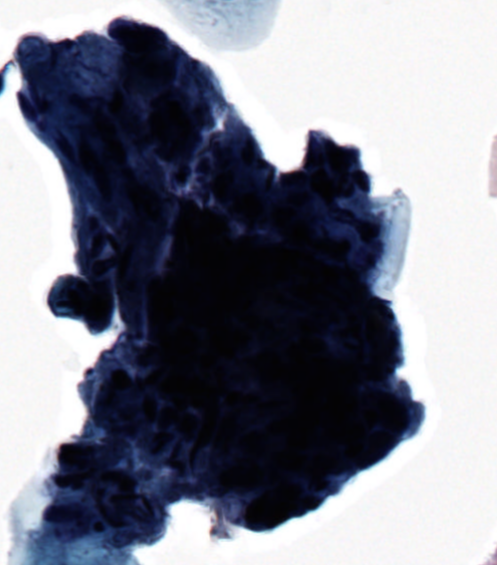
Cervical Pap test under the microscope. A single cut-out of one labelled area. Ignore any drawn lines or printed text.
Finding: endocervical cell(s)
Category: normal cellular component